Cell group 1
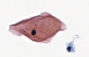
Pap test, light microscopy.
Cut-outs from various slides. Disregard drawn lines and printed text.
Interpretation: superficial squamous cell(s).
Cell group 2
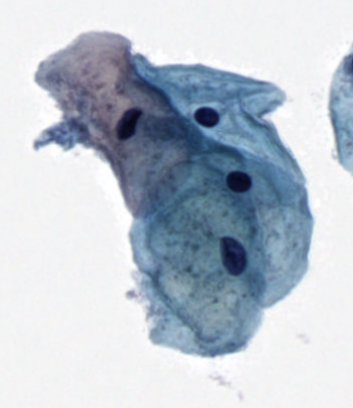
Interpretation: intermediate squamous cell(s).
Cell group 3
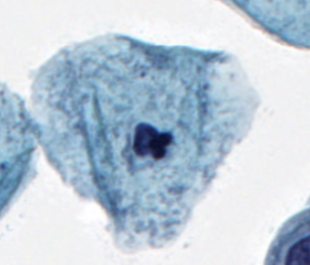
Intermediate squamous cell(s). Category: normal cellular component.
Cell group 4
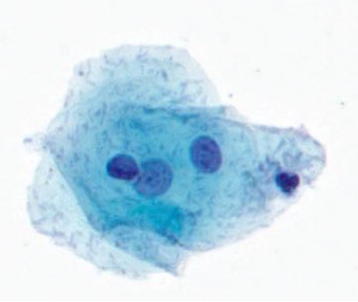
Intermediate squamous cell(s).